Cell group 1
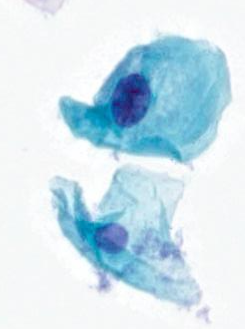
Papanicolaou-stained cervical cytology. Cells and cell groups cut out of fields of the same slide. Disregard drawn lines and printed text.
{"finding": "intermediate squamous cell(s)", "category": "normal cellular component"}
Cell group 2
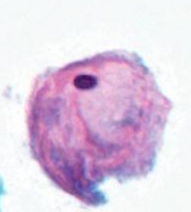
{"finding": "superficial squamous cell(s)", "category": "normal cellular component"}
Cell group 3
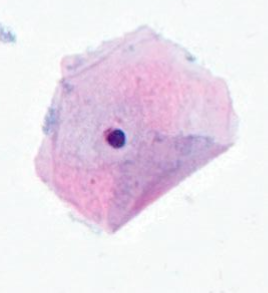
{"finding": "superficial squamous cell(s)", "category": "normal cellular component"}